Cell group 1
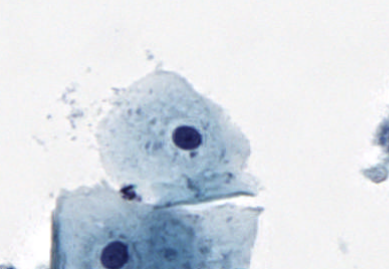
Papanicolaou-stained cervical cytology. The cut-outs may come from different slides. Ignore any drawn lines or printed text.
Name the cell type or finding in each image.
The finding here is intermediate squamous cell(s).
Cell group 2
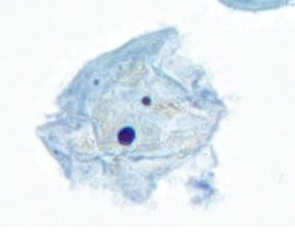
This shows superficial squamous cell(s).
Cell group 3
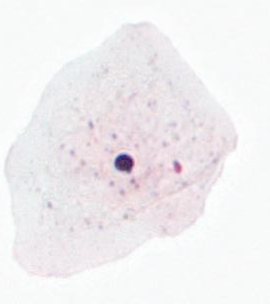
The finding here is superficial squamous cell(s).
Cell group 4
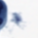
The finding here is Trichomonas vaginalis.